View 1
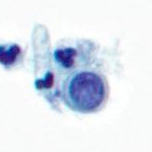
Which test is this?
Papanicolaou-stained cervical cytology.
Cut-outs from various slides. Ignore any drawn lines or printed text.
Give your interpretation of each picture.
Interpretation: endometrial cells.
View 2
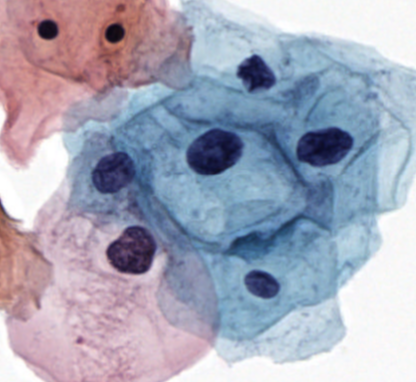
Interpretation: low-grade squamous intraepithelial lesion (LSIL).